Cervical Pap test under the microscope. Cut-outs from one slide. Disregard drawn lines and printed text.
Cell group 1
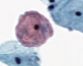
{"finding": "Gardnerella vaginalis", "category": "organism"}
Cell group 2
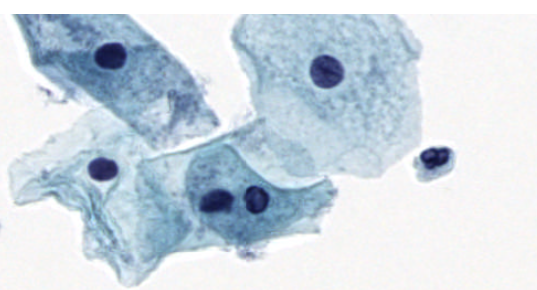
{"finding": "intermediate squamous cell(s)", "category": "normal cellular component"}
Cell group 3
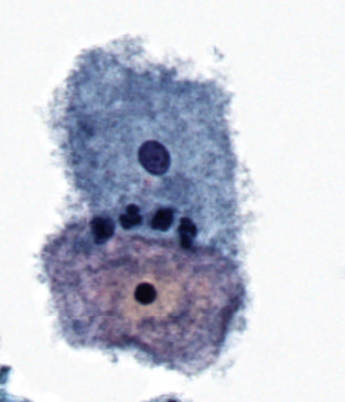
{"finding": "Gardnerella vaginalis", "category": "organism"}
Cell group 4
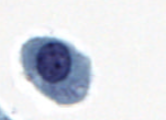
{"finding": "squamous metaplasia", "category": "non-neoplastic finding"}